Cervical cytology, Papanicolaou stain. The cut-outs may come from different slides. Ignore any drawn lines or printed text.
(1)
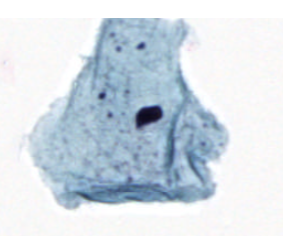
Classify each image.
Interpretation: superficial squamous cell(s).
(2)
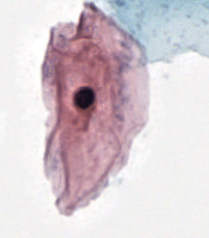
Superficial squamous cell(s).
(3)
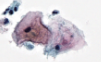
Interpretation: superficial squamous cell(s).
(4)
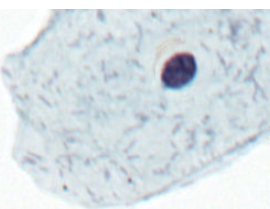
Seen here: intermediate squamous cell(s) (category: normal cellular component).
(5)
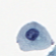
Squamous metaplasia.
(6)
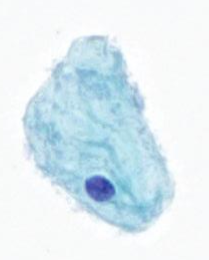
Intermediate squamous cell(s).
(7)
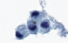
The finding here is LSIL.
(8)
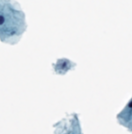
The finding here is Trichomonas vaginalis.